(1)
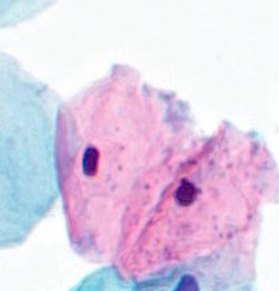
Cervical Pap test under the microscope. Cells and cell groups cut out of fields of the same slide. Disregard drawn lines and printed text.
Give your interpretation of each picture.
Superficial squamous cell(s). Category: normal cellular component.
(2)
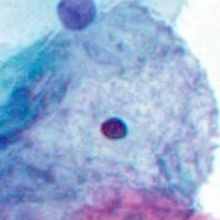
Interpretation: Gardnerella vaginalis.
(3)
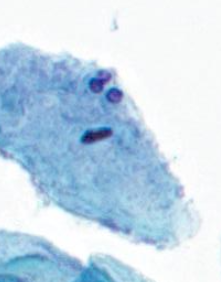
Read as Gardnerella vaginalis.
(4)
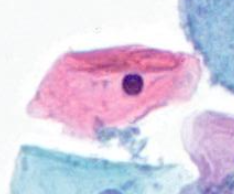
This shows superficial squamous cell(s).